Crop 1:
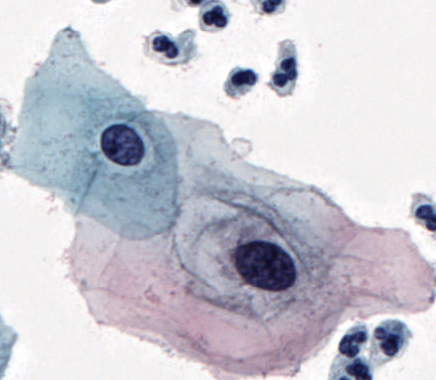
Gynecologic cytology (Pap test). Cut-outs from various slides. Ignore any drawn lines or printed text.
{"finding": "ASC-US", "category": "epithelial cell abnormality, squamous"}
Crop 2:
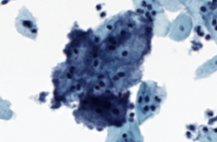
{"finding": "Gardnerella vaginalis", "category": "organism"}